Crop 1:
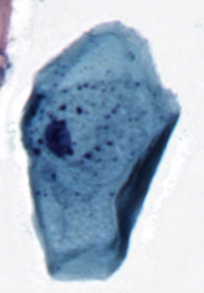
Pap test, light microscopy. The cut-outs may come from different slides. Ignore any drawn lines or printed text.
Intermediate squamous cell(s). Category: normal cellular component.
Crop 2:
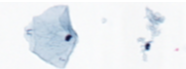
This shows superficial squamous cell(s).
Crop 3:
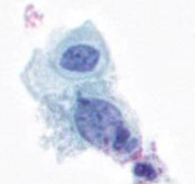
This shows low-grade squamous intraepithelial lesion (LSIL).
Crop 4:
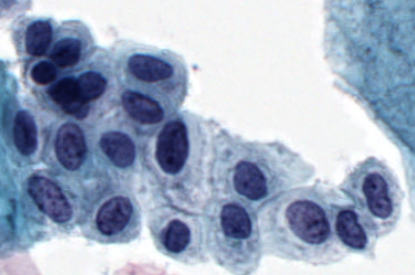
HSIL.
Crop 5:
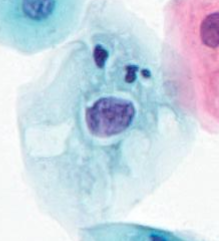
Intermediate squamous cell(s). Category: normal cellular component.
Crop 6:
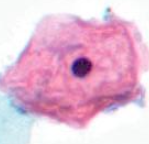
Superficial squamous cell(s). Category: normal cellular component.